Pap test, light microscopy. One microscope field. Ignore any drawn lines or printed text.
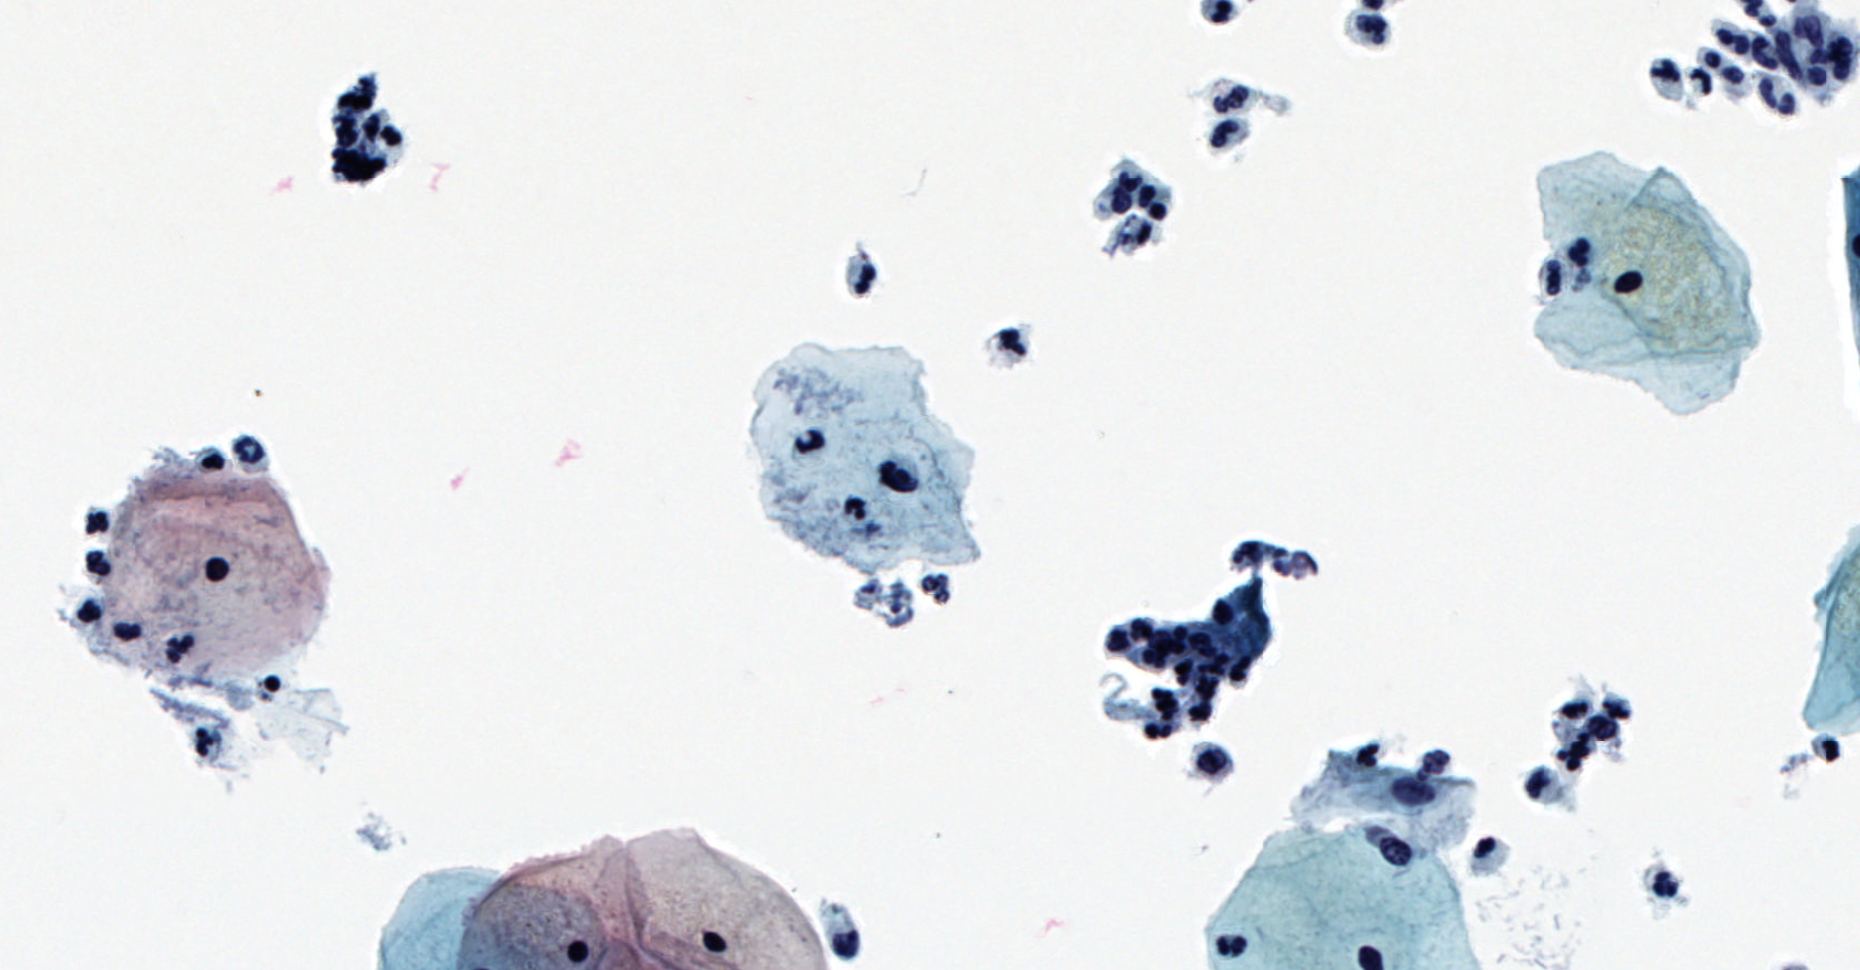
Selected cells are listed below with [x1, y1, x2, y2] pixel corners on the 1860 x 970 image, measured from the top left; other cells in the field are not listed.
Superficial squamous cell(s) at [76, 412, 398, 722]
Intermediate squamous cell(s) at [671, 285, 1080, 654]
Superficial squamous cell(s) at [1149, 755, 1580, 970]
Superficial squamous cell(s) at [1421, 86, 1840, 477]